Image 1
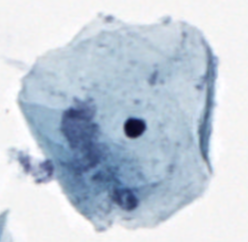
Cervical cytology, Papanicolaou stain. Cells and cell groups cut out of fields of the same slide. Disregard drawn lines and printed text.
{"finding": "superficial squamous cell(s)", "category": "normal cellular component"}
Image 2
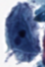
{"finding": "Gardnerella vaginalis", "category": "organism"}
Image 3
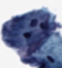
{"finding": "Gardnerella vaginalis", "category": "organism"}